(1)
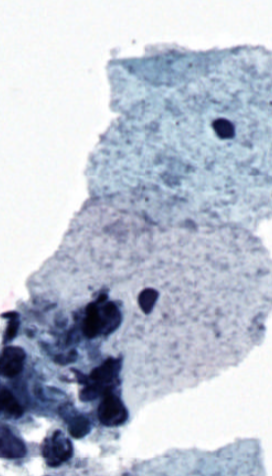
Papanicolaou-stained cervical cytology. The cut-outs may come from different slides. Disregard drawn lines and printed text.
The finding here is superficial squamous cell(s).
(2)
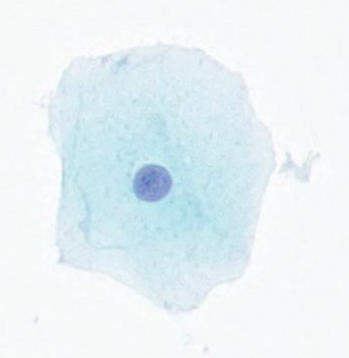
The finding here is intermediate squamous cell(s).
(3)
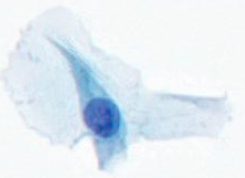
This shows intermediate squamous cell(s).
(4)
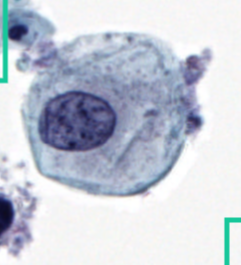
Read as ASC-H.
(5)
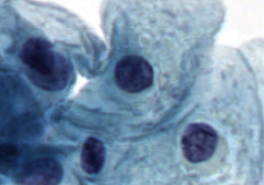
Interpretation: intermediate squamous cell(s).
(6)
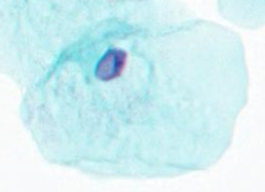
Seen here: intermediate squamous cell(s) (category: normal cellular component).
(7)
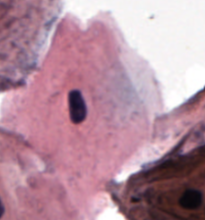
Superficial squamous cell(s). Category: normal cellular component.
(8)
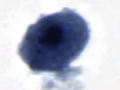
Basal cell(s). Category: normal cellular component.